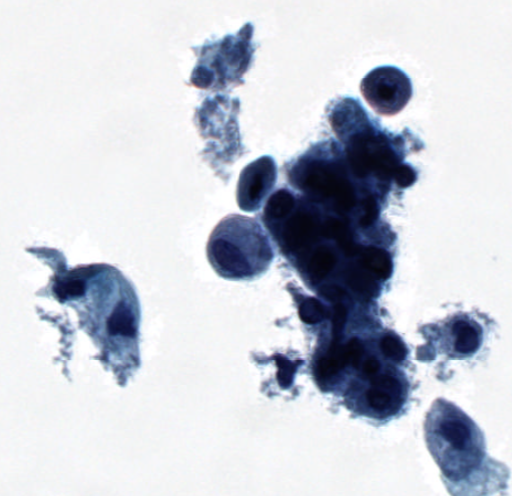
Cervical Pap test under the microscope.
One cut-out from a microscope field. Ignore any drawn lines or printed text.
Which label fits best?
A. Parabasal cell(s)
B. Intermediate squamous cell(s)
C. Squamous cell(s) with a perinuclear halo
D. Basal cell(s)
D. Basal cell(s)